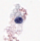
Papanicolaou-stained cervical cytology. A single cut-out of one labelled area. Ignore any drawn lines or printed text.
Interpretation: neutrophil(s).